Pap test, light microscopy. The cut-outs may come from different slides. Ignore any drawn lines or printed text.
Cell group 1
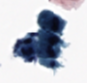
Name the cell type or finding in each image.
Read as endocervical cell(s).
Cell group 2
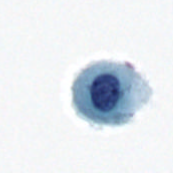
Interpretation: parabasal cell(s).
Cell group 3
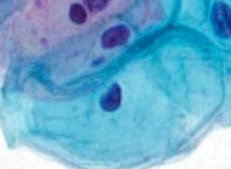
The finding here is intermediate squamous cell(s).
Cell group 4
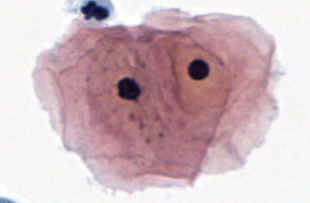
Interpretation: superficial squamous cell(s).